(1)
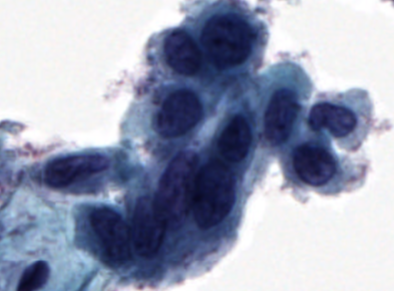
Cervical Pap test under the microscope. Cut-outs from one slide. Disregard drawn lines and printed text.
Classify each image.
This shows atypical squamous cells, cannot exclude HSIL (ASC-H).
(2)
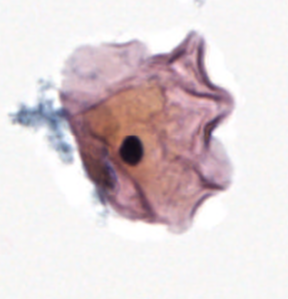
Read as superficial squamous cell(s).
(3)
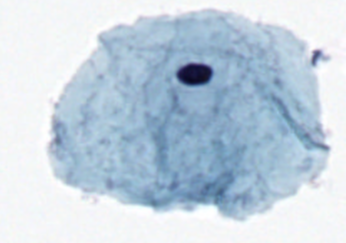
Superficial squamous cell(s). Category: normal cellular component.
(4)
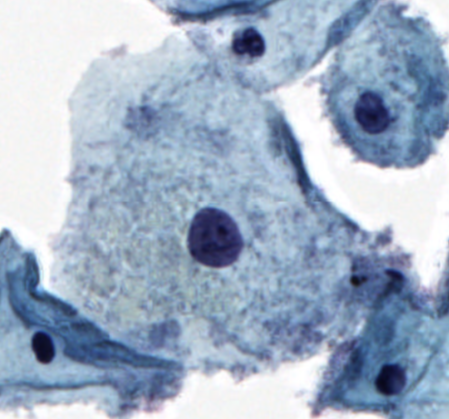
Read as intermediate squamous cell(s).
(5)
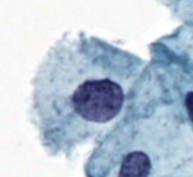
ASC-US. Category: epithelial cell abnormality, squamous.
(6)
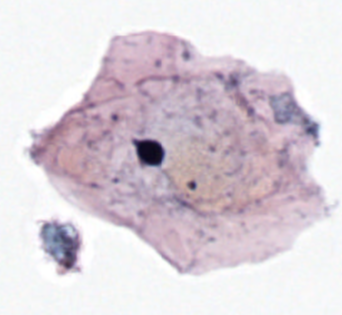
This shows superficial squamous cell(s).
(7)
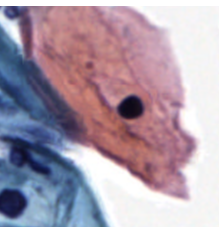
Seen here: superficial squamous cell(s) (category: normal cellular component).
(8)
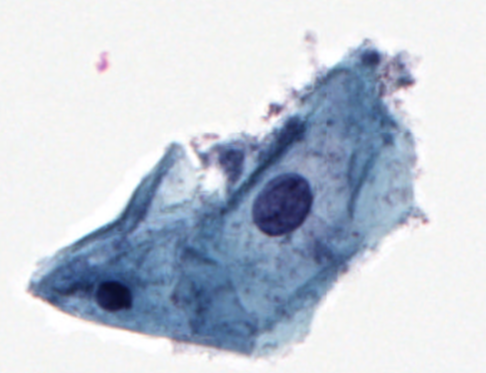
Read as LSIL.